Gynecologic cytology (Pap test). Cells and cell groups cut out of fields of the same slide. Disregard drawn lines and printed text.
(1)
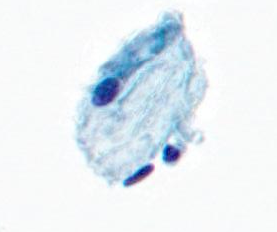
Seen here: superficial squamous cell(s) (category: normal cellular component).
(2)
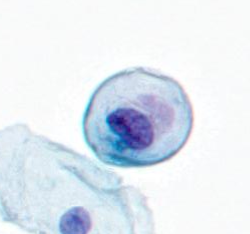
ASC-US. Category: epithelial cell abnormality, squamous.
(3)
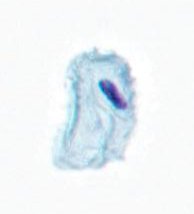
Interpretation: superficial squamous cell(s).
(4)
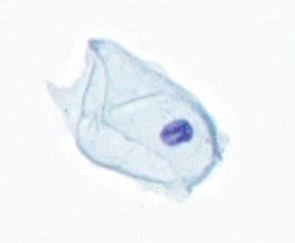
Seen here: ASC-US (category: epithelial cell abnormality, squamous).
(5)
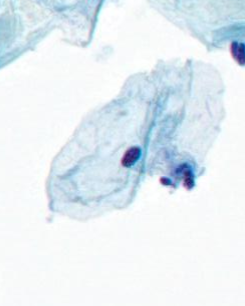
This shows superficial squamous cell(s).
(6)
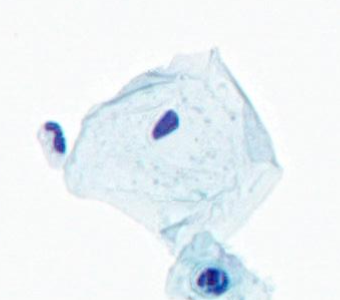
Interpretation: superficial squamous cell(s).
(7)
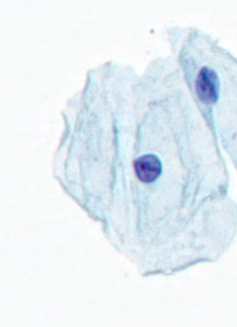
The finding here is intermediate squamous cell(s).
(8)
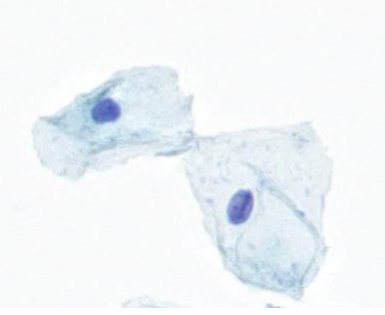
Interpretation: intermediate squamous cell(s).